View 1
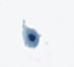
Cervical cytology, Papanicolaou stain.
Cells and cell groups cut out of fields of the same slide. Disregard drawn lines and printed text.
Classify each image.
Parabasal cell(s). Category: normal cellular component.
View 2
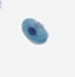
The finding here is parabasal cell(s).
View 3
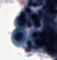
Parabasal cell(s).
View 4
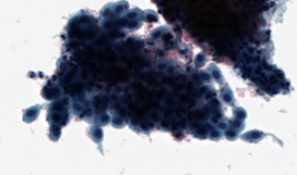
Squamous metaplasia. Category: non-neoplastic finding.